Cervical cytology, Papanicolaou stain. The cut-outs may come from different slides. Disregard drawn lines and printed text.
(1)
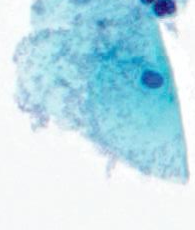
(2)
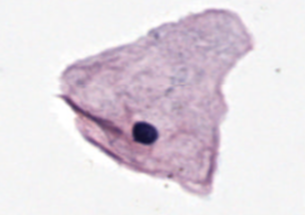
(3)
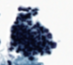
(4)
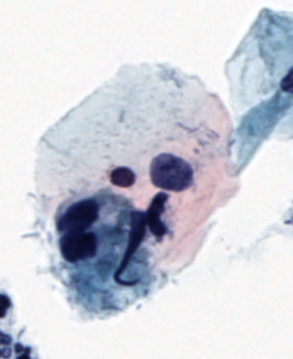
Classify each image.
Image 1: superficial squamous cell(s)
Image 2: superficial squamous cell(s)
Image 3: neutrophil(s)
Image 4: intermediate squamous cell(s)